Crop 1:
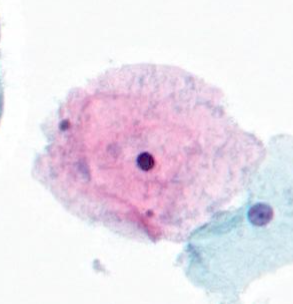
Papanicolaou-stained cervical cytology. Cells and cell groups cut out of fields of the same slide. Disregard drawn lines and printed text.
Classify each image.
Superficial squamous cell(s). Category: normal cellular component.
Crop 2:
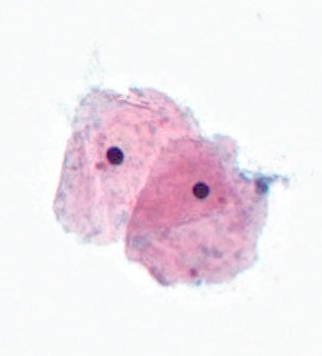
Superficial squamous cell(s). Category: normal cellular component.
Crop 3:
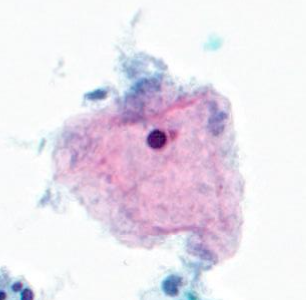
Superficial squamous cell(s). Category: normal cellular component.
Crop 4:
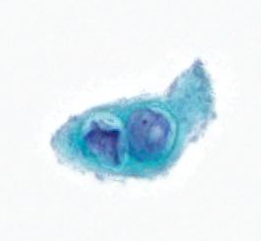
Cell(s) infected with herpes simplex virus (HSV).
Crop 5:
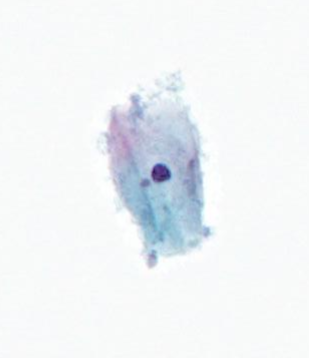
Superficial squamous cell(s).
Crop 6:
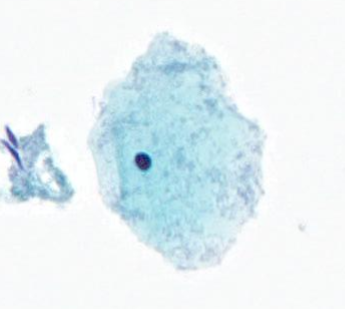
This shows superficial squamous cell(s).